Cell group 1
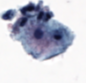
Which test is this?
Cervical cytology, Papanicolaou stain.
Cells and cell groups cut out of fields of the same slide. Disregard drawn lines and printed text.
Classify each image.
Read as shift in flora suggestive of bacterial vaginosis.
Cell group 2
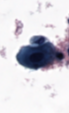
Interpretation: HSV-infected cell(s).
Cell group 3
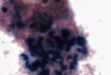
This shows shift in flora suggestive of bacterial vaginosis.
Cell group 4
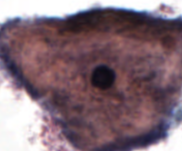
Seen here: superficial squamous cell(s) (category: normal cellular component).
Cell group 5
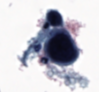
This shows HSV-infected cell(s).